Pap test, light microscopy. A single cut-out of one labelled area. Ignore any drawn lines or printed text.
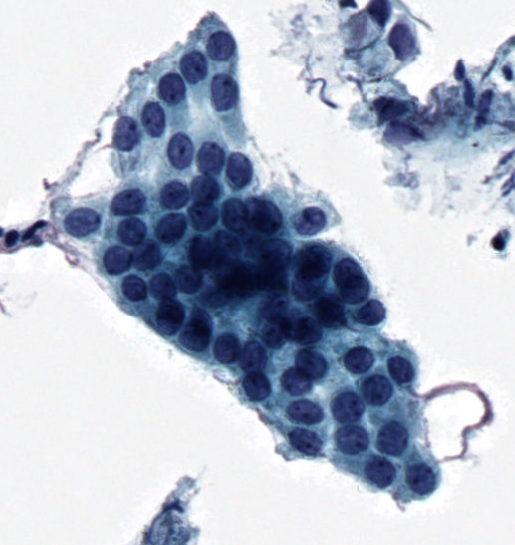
Finding: endocervical glandular cell(s)
Category: normal cellular component